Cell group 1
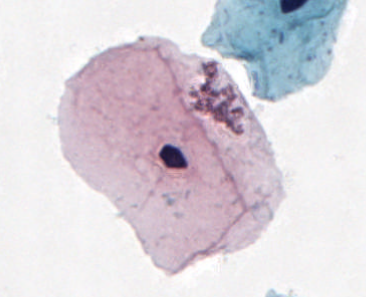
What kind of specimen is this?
Gynecologic cytology (Pap test).
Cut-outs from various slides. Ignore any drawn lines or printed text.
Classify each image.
Read as superficial squamous cell(s).
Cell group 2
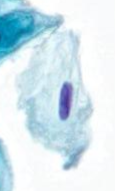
This shows intermediate squamous cell(s).
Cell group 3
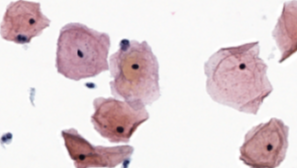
The finding here is superficial squamous cell(s).
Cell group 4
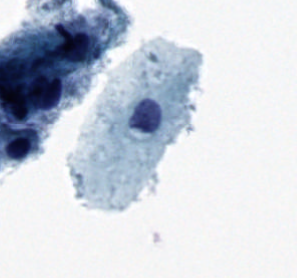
Seen here: intermediate squamous cell(s) (category: normal cellular component).
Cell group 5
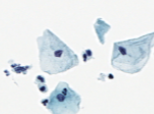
Intermediate squamous cell(s). Category: normal cellular component.